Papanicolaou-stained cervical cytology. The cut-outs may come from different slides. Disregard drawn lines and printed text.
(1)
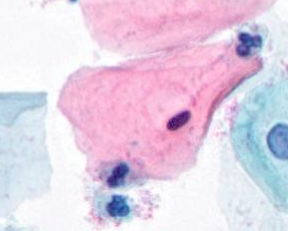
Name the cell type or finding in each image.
Seen here: superficial squamous cell(s) (category: normal cellular component).
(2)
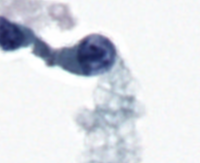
Read as squamous metaplasia.
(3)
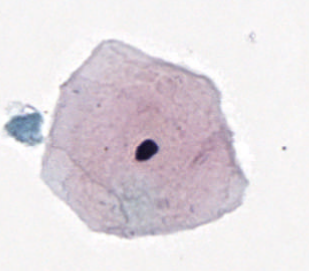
Seen here: superficial squamous cell(s) (category: normal cellular component).
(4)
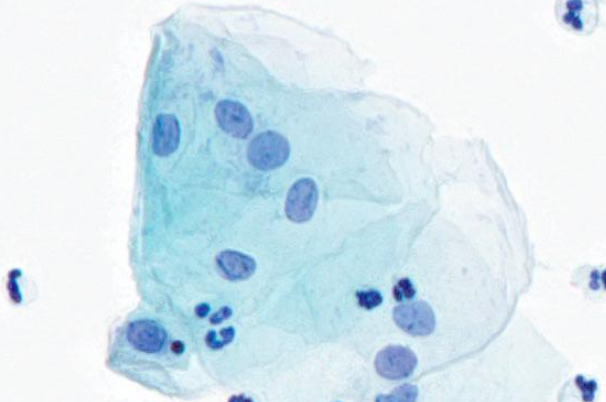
Read as intermediate squamous cell(s).
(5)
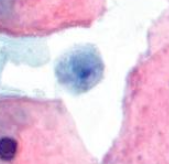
This shows Trichomonas vaginalis.